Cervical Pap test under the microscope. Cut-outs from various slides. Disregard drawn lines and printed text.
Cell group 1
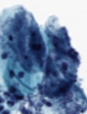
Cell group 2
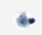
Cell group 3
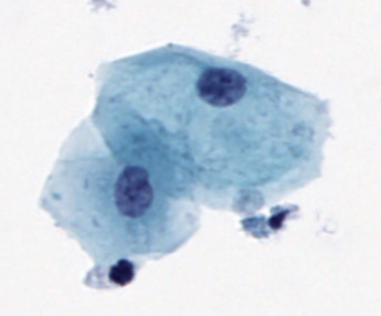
Cell group 1: Gardnerella vaginalis
Cell group 2: Trichomonas vaginalis
Cell group 3: intermediate squamous cell(s)